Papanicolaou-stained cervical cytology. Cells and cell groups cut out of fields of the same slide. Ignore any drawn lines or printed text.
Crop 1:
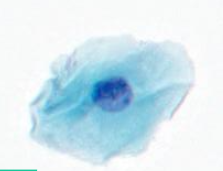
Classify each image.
Intermediate squamous cell(s).
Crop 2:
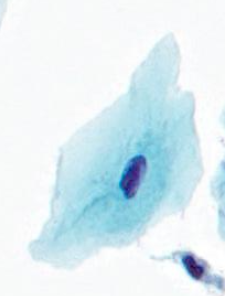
The finding here is superficial squamous cell(s).
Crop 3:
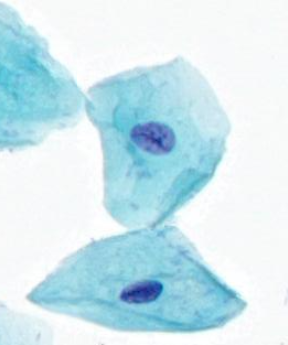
Intermediate squamous cell(s).
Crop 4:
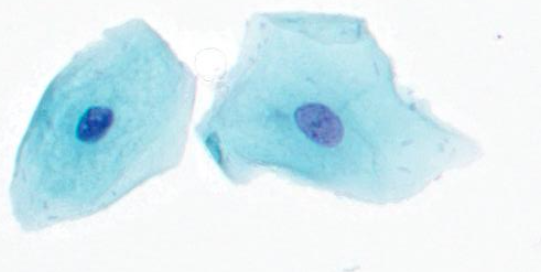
Intermediate squamous cell(s).
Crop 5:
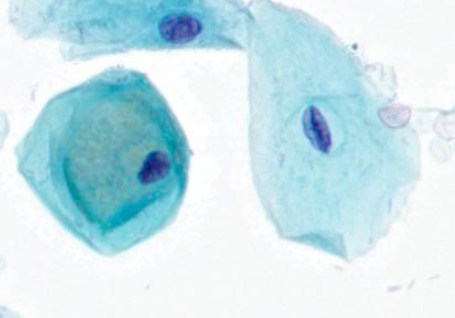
This shows intermediate squamous cell(s).
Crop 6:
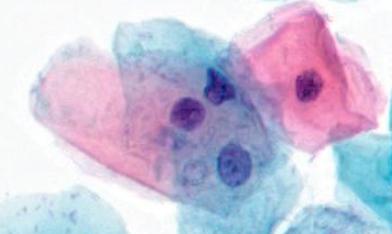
Superficial squamous cell(s).